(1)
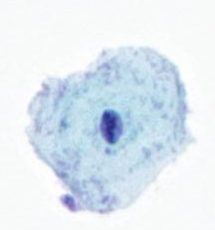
Cervical cytology, Papanicolaou stain.
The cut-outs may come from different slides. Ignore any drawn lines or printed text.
Finding: intermediate squamous cell(s)
Category: normal cellular component
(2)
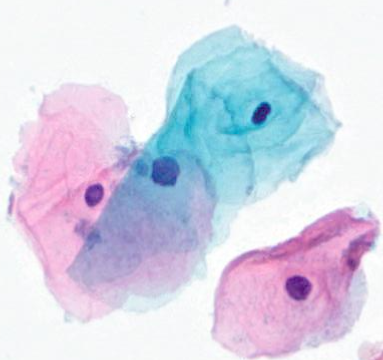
Finding: superficial squamous cell(s)
Category: normal cellular component
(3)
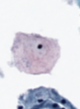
Finding: superficial squamous cell(s)
Category: normal cellular component
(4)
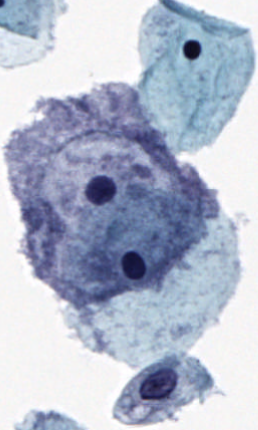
Finding: shift in flora suggestive of bacterial vaginosis
Category: organism